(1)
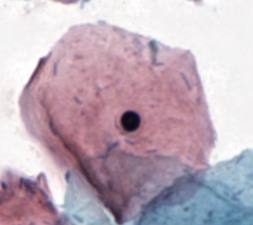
Pap test, light microscopy.
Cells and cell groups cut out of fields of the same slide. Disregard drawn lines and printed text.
{"finding": "superficial squamous cell(s)", "category": "normal cellular component"}
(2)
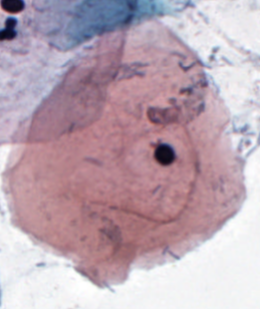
{"finding": "superficial squamous cell(s)", "category": "normal cellular component"}
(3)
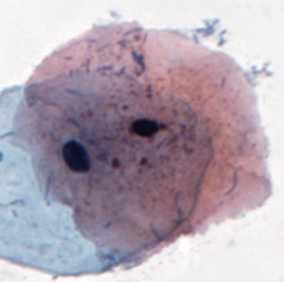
{"finding": "superficial squamous cell(s)", "category": "normal cellular component"}
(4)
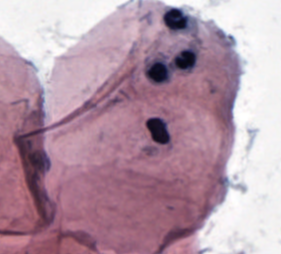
{"finding": "superficial squamous cell(s)", "category": "normal cellular component"}
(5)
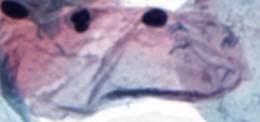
{"finding": "superficial squamous cell(s)", "category": "normal cellular component"}
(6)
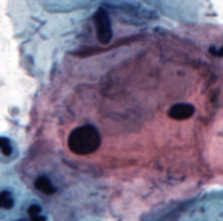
{"finding": "superficial squamous cell(s)", "category": "normal cellular component"}
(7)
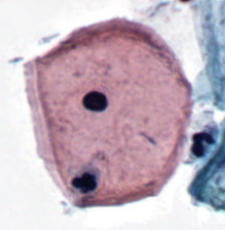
{"finding": "superficial squamous cell(s)", "category": "normal cellular component"}
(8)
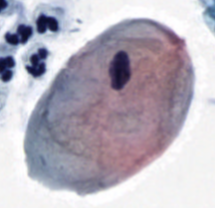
{"finding": "superficial squamous cell(s)", "category": "normal cellular component"}